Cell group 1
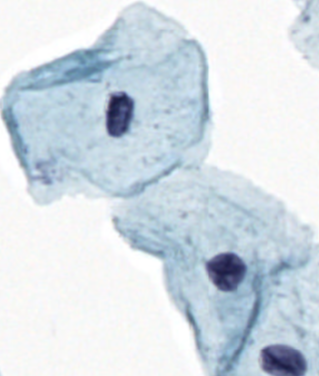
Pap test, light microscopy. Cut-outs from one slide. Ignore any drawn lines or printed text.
Intermediate squamous cell(s).
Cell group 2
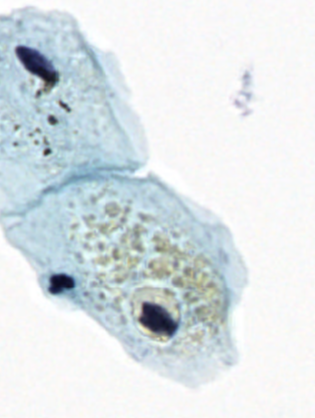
This shows superficial squamous cell(s).
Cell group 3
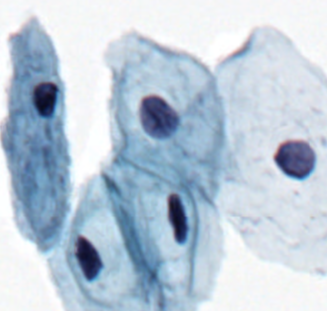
Intermediate squamous cell(s). Category: normal cellular component.
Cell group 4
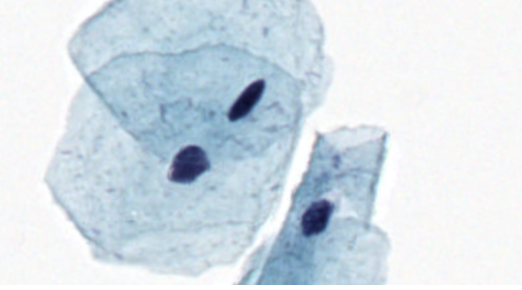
Intermediate squamous cell(s).
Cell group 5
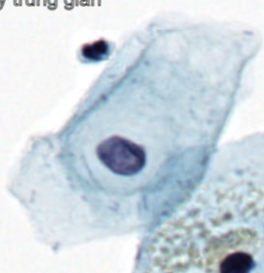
Interpretation: intermediate squamous cell(s).
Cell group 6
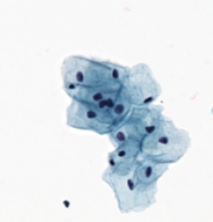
Seen here: intermediate squamous cell(s) (category: normal cellular component).